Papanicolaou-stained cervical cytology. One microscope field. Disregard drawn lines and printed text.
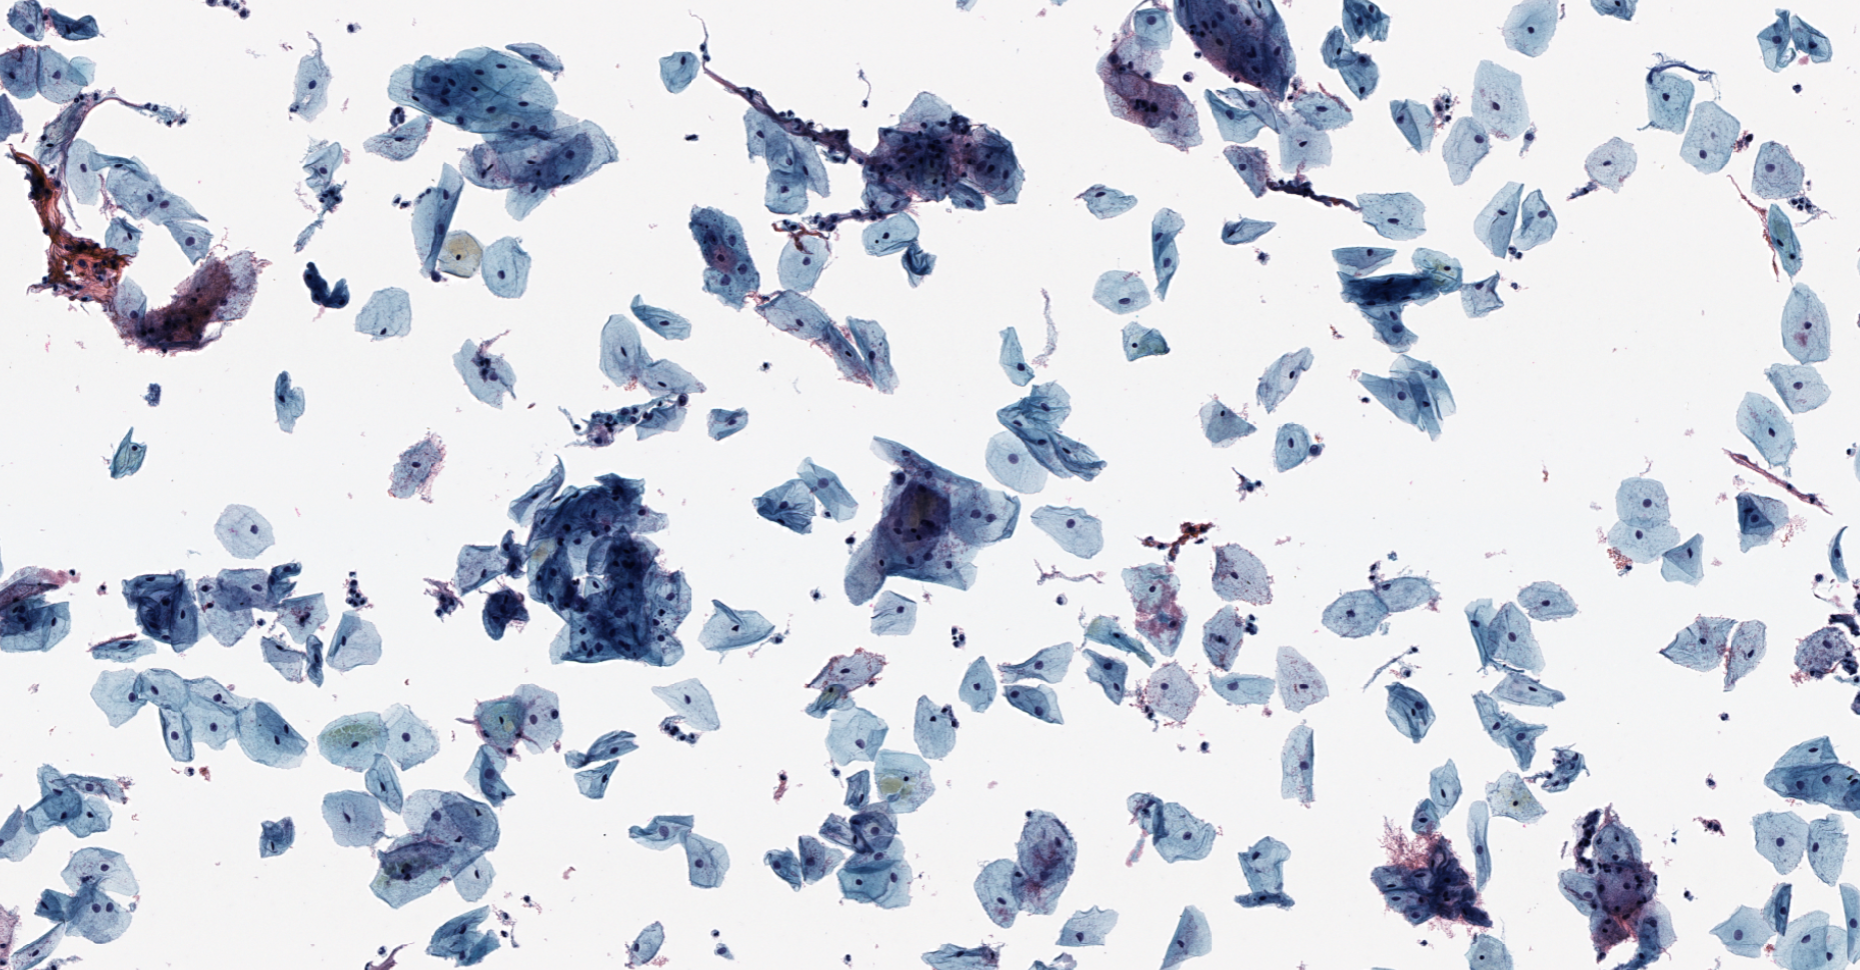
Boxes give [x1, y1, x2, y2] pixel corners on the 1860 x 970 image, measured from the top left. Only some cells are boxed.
1. Intermediate squamous cell(s): [207, 490, 281, 565]
2. Intermediate squamous cell(s): [319, 680, 448, 868]
3. Intermediate squamous cell(s): [350, 279, 431, 348]
4. Intermediate squamous cell(s): [835, 416, 1108, 604]
5. Intermediate squamous cell(s): [970, 796, 1086, 936]
6. Intermediate squamous cell(s): [1078, 176, 1196, 370]
7. Intermediate squamous cell(s): [1117, 774, 1235, 879]
8. Intermediate squamous cell(s): [1199, 337, 1340, 487]
9. Intermediate squamous cell(s): [1257, 637, 1351, 829]
10. Intermediate squamous cell(s): [1361, 344, 1470, 471]
11. Intermediate squamous cell(s): [1420, 49, 1550, 197]
12. Intermediate squamous cell(s): [1459, 573, 1574, 780]
13. Intermediate squamous cell(s): [1600, 461, 1704, 604]
14. Intermediate squamous cell(s): [1638, 52, 1828, 224]
15. Intermediate squamous cell(s): [1749, 277, 1837, 466]